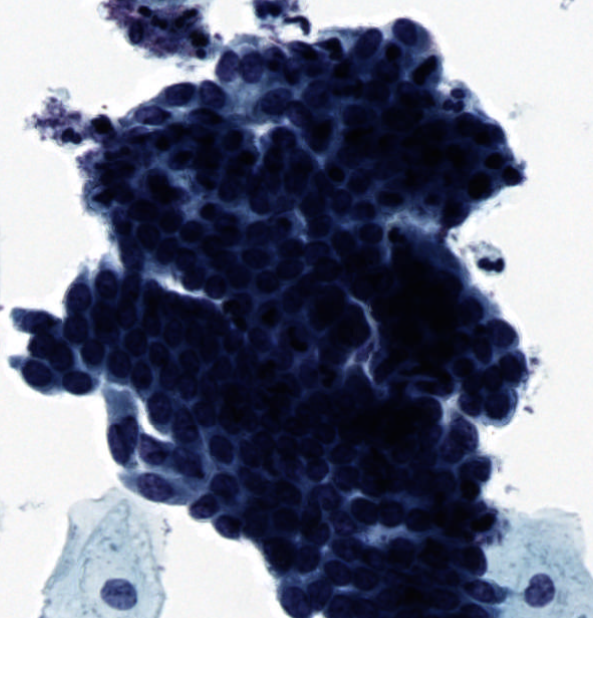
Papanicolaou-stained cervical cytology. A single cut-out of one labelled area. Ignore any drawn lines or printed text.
{"finding": "parabasal cell(s)", "category": "normal cellular component"}